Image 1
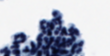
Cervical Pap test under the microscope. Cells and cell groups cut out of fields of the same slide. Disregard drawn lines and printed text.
The finding here is neutrophil(s).
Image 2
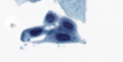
Squamous metaplasia. Category: non-neoplastic finding.
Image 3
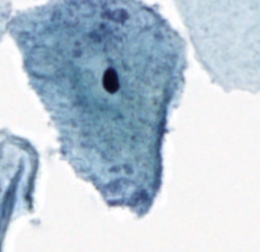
Read as superficial squamous cell(s).
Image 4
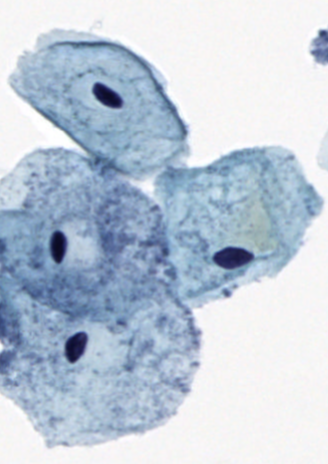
Interpretation: superficial squamous cell(s).
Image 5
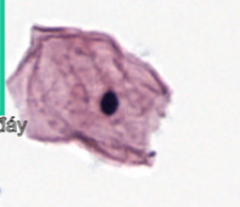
Seen here: superficial squamous cell(s) (category: normal cellular component).